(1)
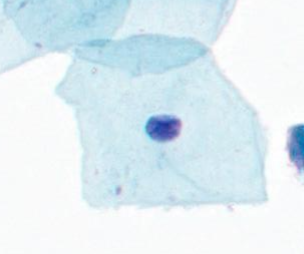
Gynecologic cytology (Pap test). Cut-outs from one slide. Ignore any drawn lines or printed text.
Intermediate squamous cell(s). Category: normal cellular component.
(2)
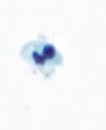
The finding here is polymorphonuclear neutrophil(s).
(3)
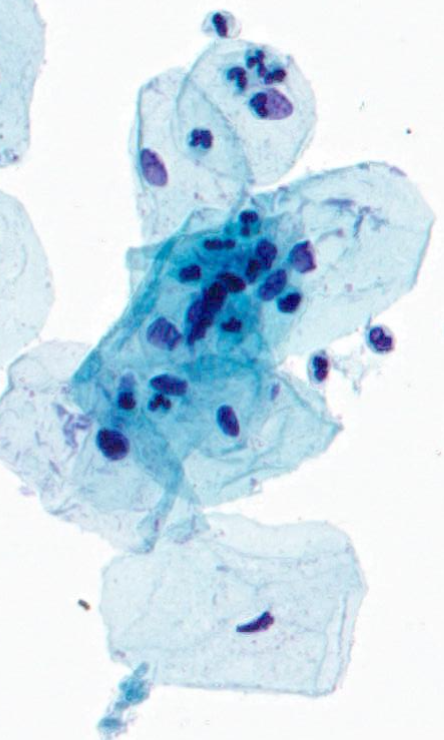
Interpretation: intermediate squamous cell(s).
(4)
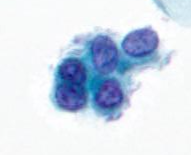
Interpretation: high-grade squamous intraepithelial lesion (HSIL).
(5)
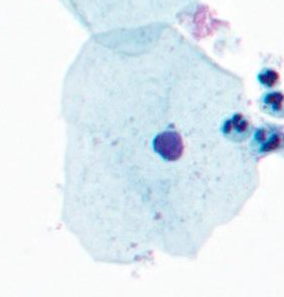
Intermediate squamous cell(s). Category: normal cellular component.